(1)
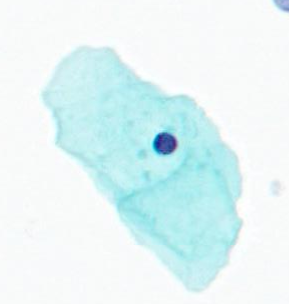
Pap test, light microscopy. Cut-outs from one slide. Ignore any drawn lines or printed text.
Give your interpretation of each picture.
This shows superficial squamous cell(s).
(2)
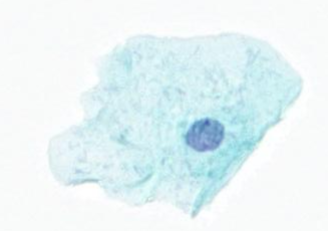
The finding here is intermediate squamous cell(s).
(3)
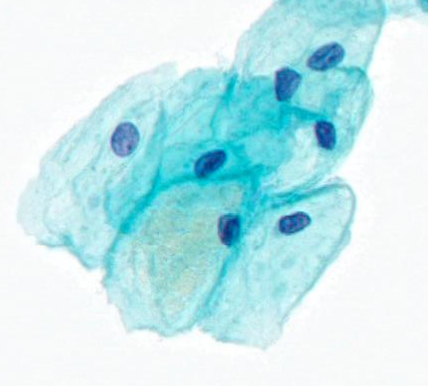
Intermediate squamous cell(s).
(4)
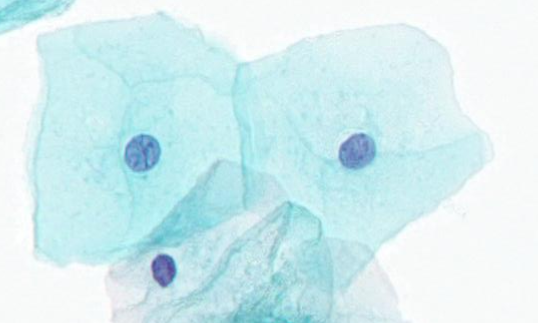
Intermediate squamous cell(s). Category: normal cellular component.
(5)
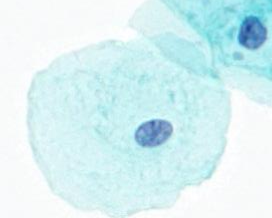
The finding here is intermediate squamous cell(s).
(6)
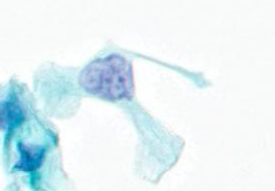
This shows ASC-H.